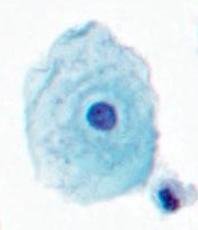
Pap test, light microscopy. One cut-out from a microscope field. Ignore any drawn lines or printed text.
Superficial squamous cell(s).